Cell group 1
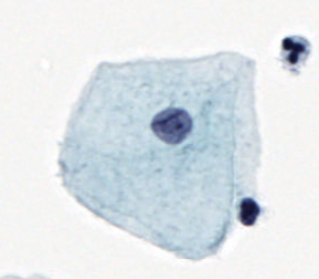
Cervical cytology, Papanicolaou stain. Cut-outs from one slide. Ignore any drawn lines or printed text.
Interpretation: intermediate squamous cell(s).
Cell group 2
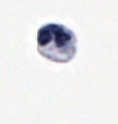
Interpretation: neutrophil(s).
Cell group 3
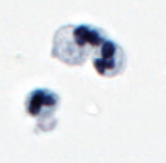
The finding here is neutrophil(s).
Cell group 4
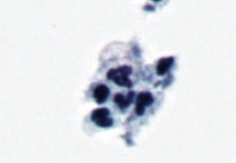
This shows neutrophil(s).
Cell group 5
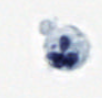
Read as neutrophil(s).
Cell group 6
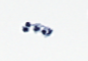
Neutrophil(s).